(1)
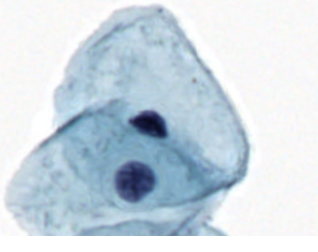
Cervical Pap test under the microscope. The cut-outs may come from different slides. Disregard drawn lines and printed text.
{"finding": "intermediate squamous cell(s)", "category": "normal cellular component"}
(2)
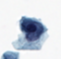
{"finding": "ASC-US", "category": "epithelial cell abnormality, squamous"}
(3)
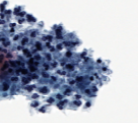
{"finding": "neutrophil(s)"}
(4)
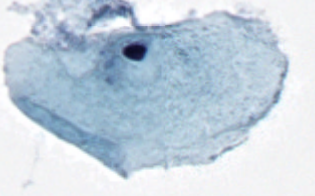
{"finding": "superficial squamous cell(s)", "category": "normal cellular component"}
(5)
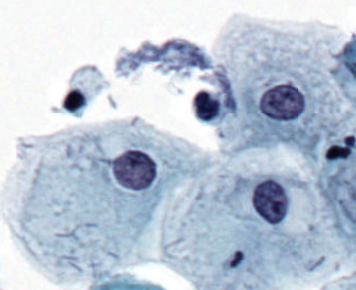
{"finding": "intermediate squamous cell(s)", "category": "normal cellular component"}